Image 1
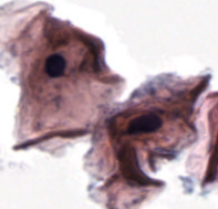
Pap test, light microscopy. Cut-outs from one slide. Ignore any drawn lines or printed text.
Superficial squamous cell(s).
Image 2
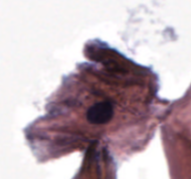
Read as superficial squamous cell(s).